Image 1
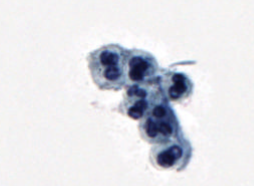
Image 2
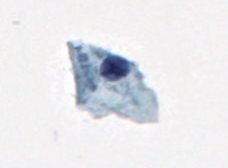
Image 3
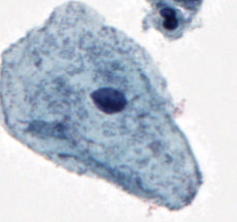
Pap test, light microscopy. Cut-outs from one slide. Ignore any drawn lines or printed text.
Image 1: polymorphonuclear neutrophil(s)
Image 2: intermediate squamous cell(s)
Image 3: intermediate squamous cell(s)